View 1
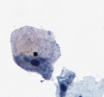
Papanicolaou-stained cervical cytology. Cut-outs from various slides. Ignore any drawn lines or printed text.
Read as Gardnerella vaginalis (shift in flora suggestive of bacterial vaginosis).
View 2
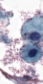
Seen here: squamous metaplasia (category: non-neoplastic finding).
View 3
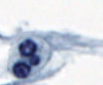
This shows neutrophil(s).
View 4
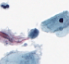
Read as Trichomonas vaginalis.